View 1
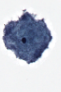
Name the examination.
Cervical Pap test under the microscope.
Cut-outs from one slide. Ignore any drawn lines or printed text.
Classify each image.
Shift in flora suggestive of bacterial vaginosis.
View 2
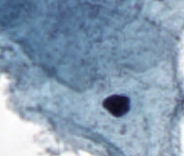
Interpretation: superficial squamous cell(s).